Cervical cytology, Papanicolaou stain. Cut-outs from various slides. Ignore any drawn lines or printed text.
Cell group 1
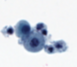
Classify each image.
Squamous metaplasia. Category: non-neoplastic finding.
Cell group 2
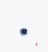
Neutrophil(s).
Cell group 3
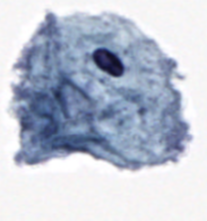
This shows superficial squamous cell(s).
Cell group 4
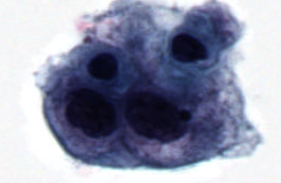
The finding here is low-grade squamous intraepithelial lesion (LSIL).